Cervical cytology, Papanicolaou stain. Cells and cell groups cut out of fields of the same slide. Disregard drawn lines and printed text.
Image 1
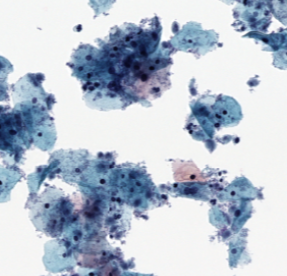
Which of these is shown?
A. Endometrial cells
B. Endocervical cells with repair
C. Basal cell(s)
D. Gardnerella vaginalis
D. Gardnerella vaginalis
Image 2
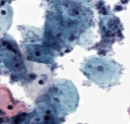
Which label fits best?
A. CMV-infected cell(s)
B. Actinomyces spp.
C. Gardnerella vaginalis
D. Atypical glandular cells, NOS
C. Gardnerella vaginalis